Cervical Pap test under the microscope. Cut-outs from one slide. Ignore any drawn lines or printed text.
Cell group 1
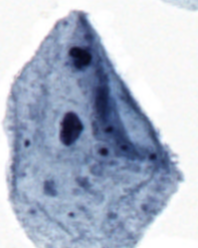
Superficial squamous cell(s).
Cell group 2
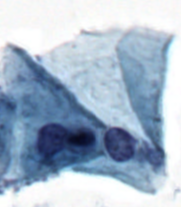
The finding here is intermediate squamous cell(s).
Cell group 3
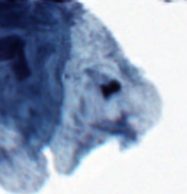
Seen here: intermediate squamous cell(s) (category: normal cellular component).
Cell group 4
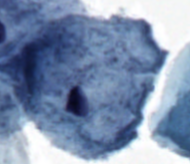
Interpretation: Gardnerella vaginalis.
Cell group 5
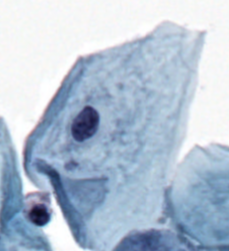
Interpretation: intermediate squamous cell(s).